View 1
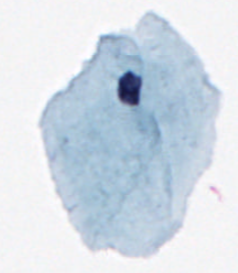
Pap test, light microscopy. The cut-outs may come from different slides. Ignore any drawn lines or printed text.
Intermediate squamous cell(s).
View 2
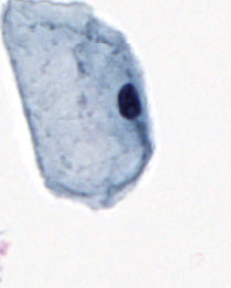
The finding here is superficial squamous cell(s).
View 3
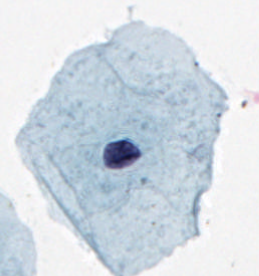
This shows intermediate squamous cell(s).
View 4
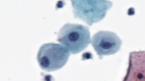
Squamous metaplasia. Category: non-neoplastic finding.
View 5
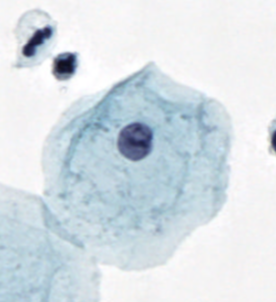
Intermediate squamous cell(s). Category: normal cellular component.
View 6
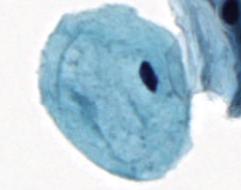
Superficial squamous cell(s). Category: normal cellular component.
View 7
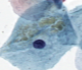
This shows intermediate squamous cell(s).
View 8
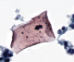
Superficial squamous cell(s). Category: normal cellular component.